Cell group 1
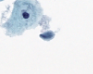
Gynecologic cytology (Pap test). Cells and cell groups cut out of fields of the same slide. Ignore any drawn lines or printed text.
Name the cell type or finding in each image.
Trichomonas vaginalis.
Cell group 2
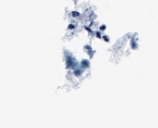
The finding here is Trichomonas vaginalis.
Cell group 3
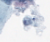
Trichomonas vaginalis. Category: organism.
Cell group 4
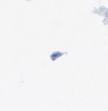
This shows Trichomonas vaginalis.
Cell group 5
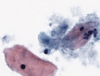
Interpretation: Trichomonas vaginalis.
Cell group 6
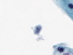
Trichomonas vaginalis. Category: organism.
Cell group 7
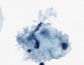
Seen here: Trichomonas vaginalis (category: organism).
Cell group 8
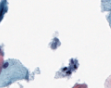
Trichomonas vaginalis.